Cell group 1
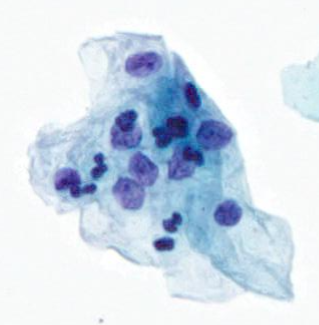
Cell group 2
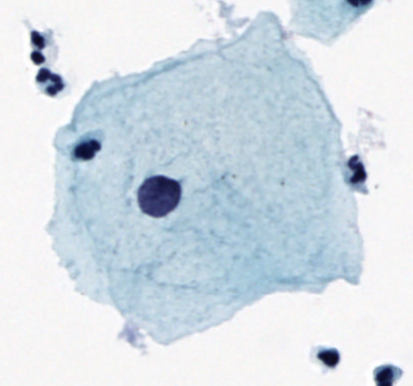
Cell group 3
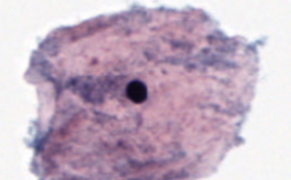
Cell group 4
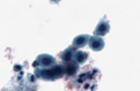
Cervical Pap test under the microscope.
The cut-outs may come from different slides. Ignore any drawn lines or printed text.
Cell group 1: intermediate squamous cell(s)
Cell group 2: intermediate squamous cell(s)
Cell group 3: superficial squamous cell(s)
Cell group 4: parabasal cell(s)